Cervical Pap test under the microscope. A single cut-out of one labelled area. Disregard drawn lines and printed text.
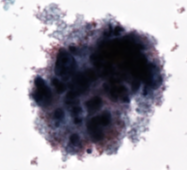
{"finding": "squamous cell carcinoma", "category": "epithelial cell abnormality, squamous"}